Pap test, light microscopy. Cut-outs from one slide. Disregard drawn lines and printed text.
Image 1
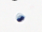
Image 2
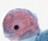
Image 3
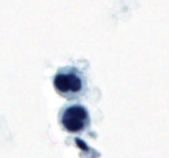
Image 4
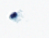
Image 1: neutrophil(s)
Image 2: superficial squamous cell(s)
Image 3: neutrophil(s)
Image 4: neutrophil(s)